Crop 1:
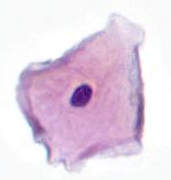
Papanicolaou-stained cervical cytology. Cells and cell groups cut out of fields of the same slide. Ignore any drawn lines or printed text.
Read as superficial squamous cell(s).
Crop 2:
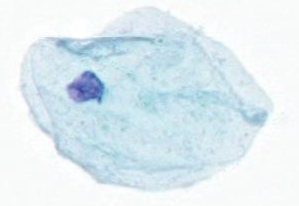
The finding here is intermediate squamous cell(s).
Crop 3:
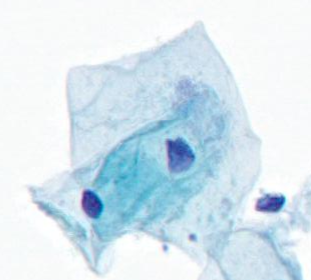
Seen here: intermediate squamous cell(s) (category: normal cellular component).
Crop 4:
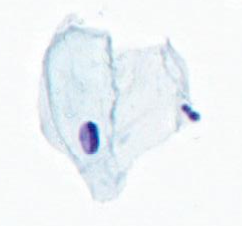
Interpretation: intermediate squamous cell(s).
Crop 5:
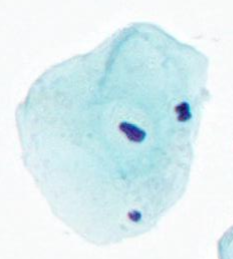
Seen here: superficial squamous cell(s) (category: normal cellular component).
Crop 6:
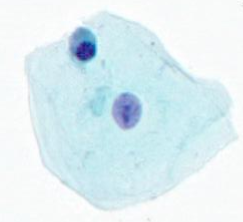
Intermediate squamous cell(s). Category: normal cellular component.